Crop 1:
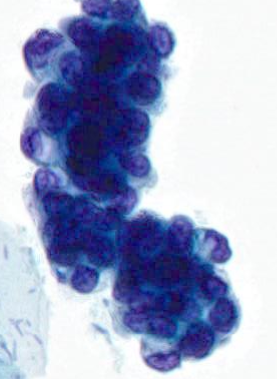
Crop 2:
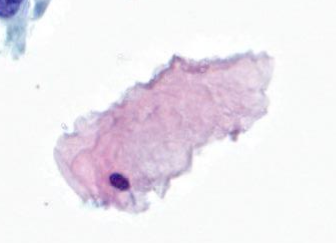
Pap test, light microscopy.
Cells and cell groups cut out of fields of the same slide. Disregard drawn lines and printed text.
Crop 1: endometrial cells
Crop 2: superficial squamous cell(s)